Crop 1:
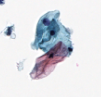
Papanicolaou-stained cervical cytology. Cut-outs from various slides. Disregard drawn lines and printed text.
Read as superficial squamous cell(s).
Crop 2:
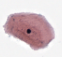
The finding here is superficial squamous cell(s).
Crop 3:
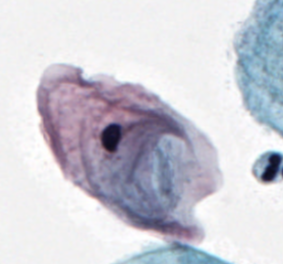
This shows superficial squamous cell(s).
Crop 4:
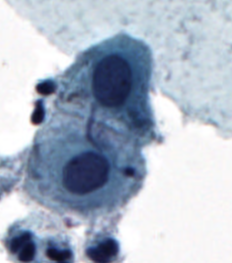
Squamous metaplasia. Category: non-neoplastic finding.
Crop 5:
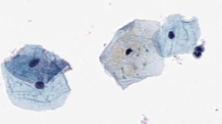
Seen here: intermediate squamous cell(s) (category: normal cellular component).
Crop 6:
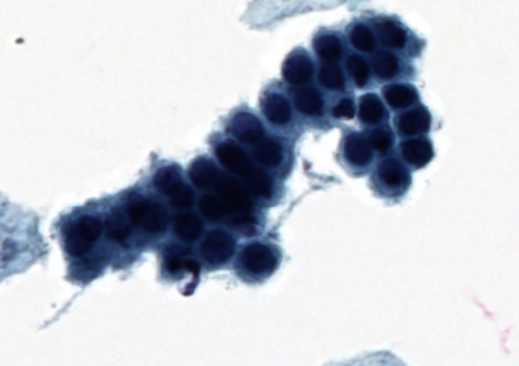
Seen here: endocervical cell(s) (category: normal cellular component).